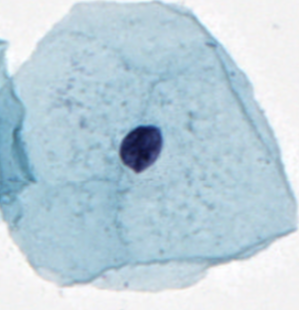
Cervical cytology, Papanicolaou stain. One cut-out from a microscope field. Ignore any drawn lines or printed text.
Finding: intermediate squamous cell(s)
Category: normal cellular component